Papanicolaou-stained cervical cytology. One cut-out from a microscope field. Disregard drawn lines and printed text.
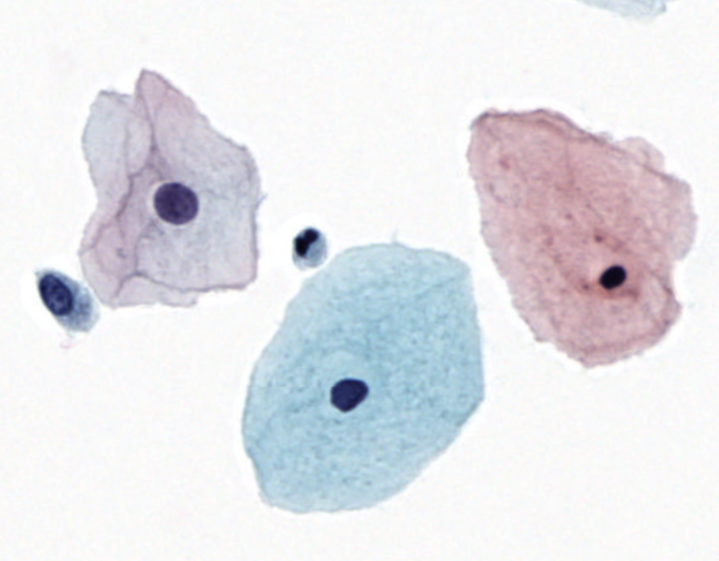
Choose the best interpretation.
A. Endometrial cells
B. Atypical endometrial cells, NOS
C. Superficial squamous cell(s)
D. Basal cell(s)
C. Superficial squamous cell(s)